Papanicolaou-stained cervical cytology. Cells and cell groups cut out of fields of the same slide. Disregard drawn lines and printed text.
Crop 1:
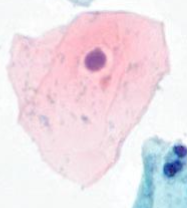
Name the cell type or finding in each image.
Superficial squamous cell(s).
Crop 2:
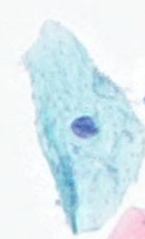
Seen here: intermediate squamous cell(s) (category: normal cellular component).
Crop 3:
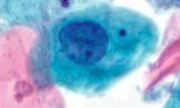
Low-grade squamous intraepithelial lesion (LSIL). Category: epithelial cell abnormality, squamous.
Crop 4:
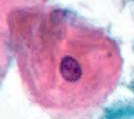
Read as atypical squamous cells of undetermined significance (ASC-US).
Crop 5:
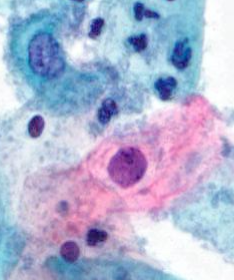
The finding here is atypical squamous cells of undetermined significance (ASC-US).
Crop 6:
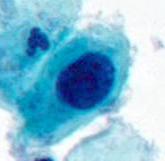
Interpretation: low-grade squamous intraepithelial lesion (LSIL).
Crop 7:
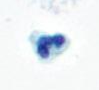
Interpretation: polymorphonuclear neutrophil(s).
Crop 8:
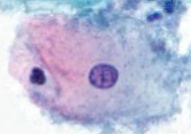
This shows Gardnerella vaginalis.